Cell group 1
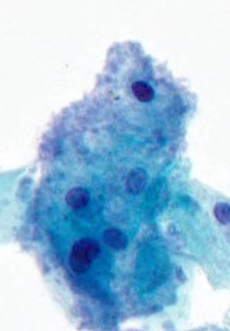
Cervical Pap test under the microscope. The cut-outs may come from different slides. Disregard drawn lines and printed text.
Read as Gardnerella vaginalis.
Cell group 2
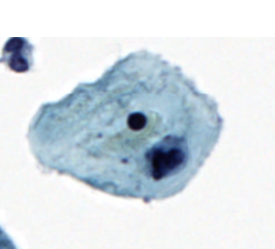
The finding here is superficial squamous cell(s).
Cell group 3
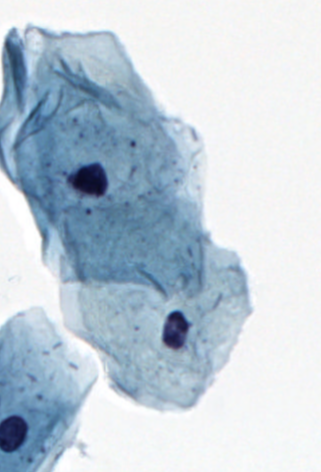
Seen here: intermediate squamous cell(s) (category: normal cellular component).